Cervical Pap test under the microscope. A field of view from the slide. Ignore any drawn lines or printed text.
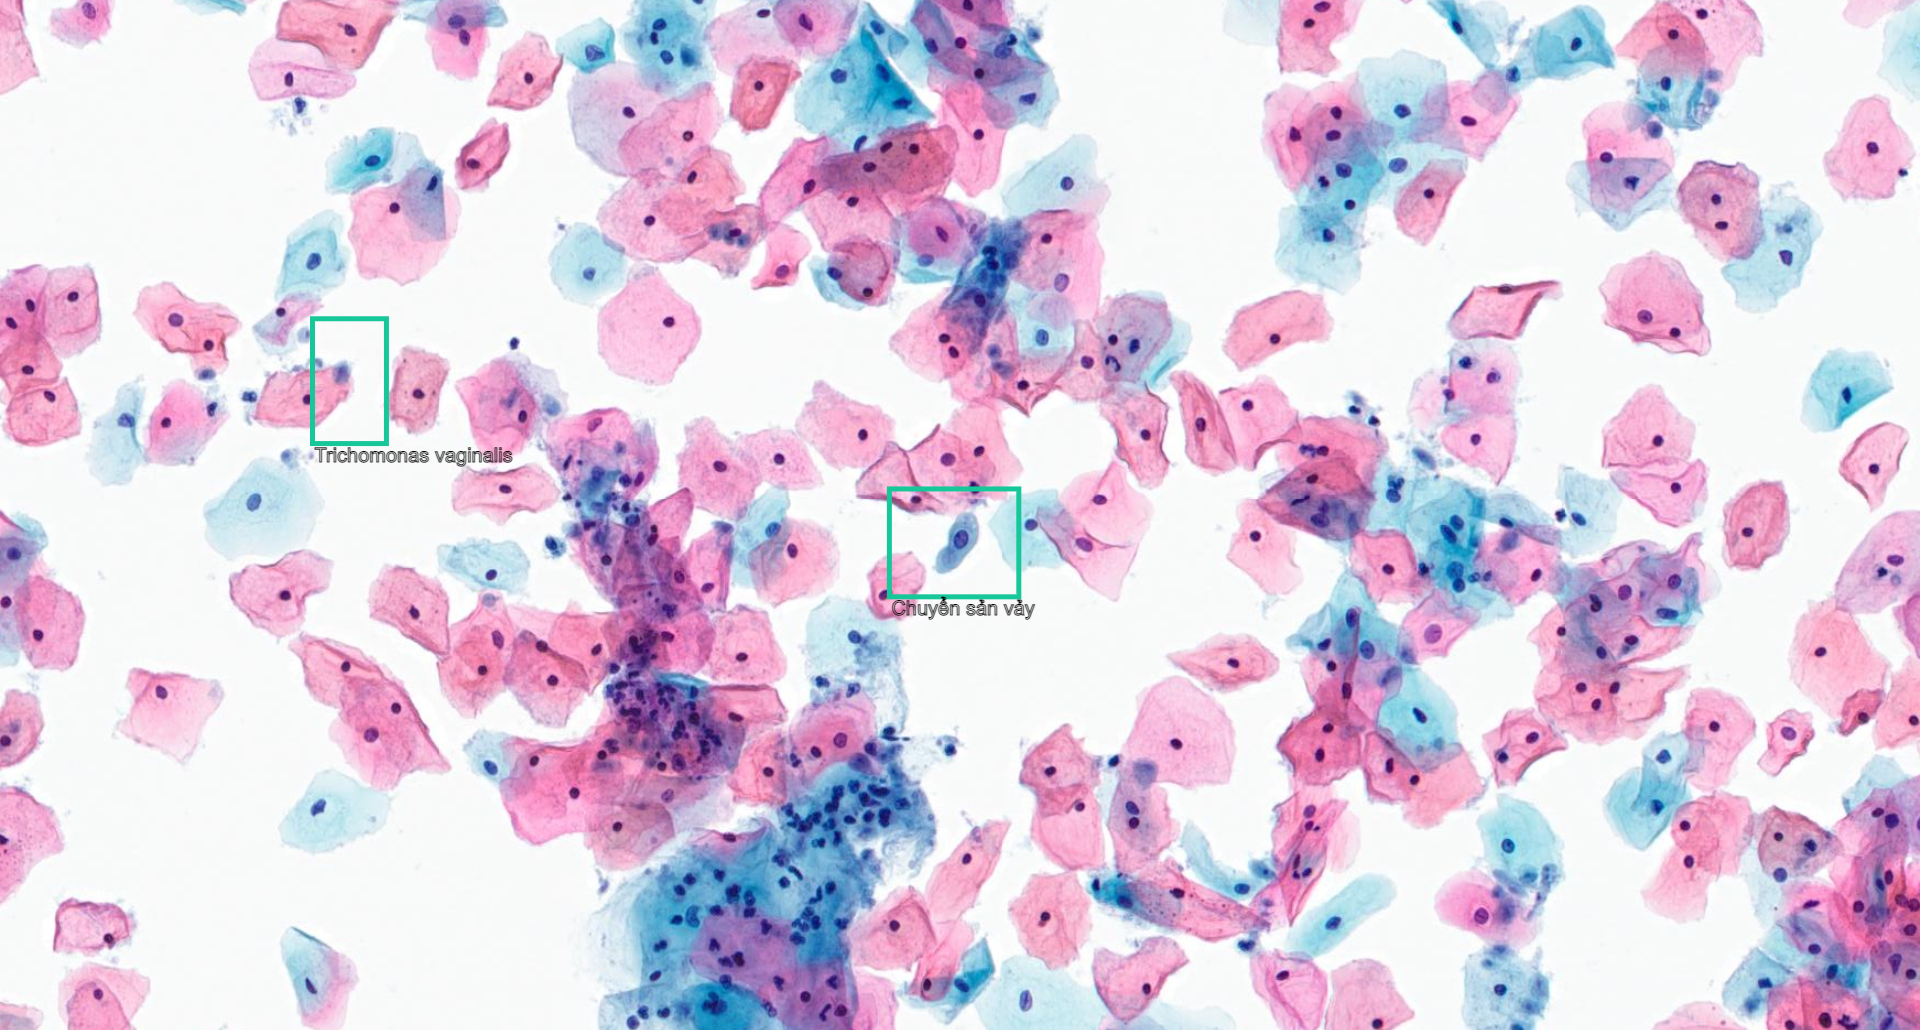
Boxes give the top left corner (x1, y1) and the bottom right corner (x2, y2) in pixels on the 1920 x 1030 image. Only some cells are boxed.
1. Superficial squamous cell(s): x1=88, y1=609, x2=271, y2=843
2. Trichomonas vaginalis: x1=312, y1=319, x2=386, y2=444
3. Squamous metaplasia: x1=889, y1=489, x2=1019, y2=597
4. Superficial squamous cell(s): x1=1570, y1=241, x2=1755, y2=401